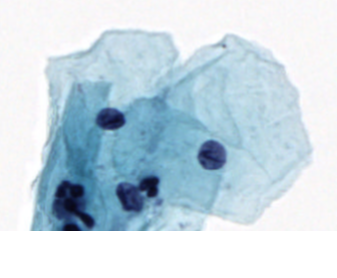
Gynecologic cytology (Pap test).
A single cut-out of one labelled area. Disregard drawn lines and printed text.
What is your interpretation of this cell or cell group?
The finding here is intermediate squamous cell(s).